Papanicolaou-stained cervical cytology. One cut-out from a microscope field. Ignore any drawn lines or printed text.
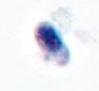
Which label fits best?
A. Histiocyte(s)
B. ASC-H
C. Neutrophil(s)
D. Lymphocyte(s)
C. Neutrophil(s)